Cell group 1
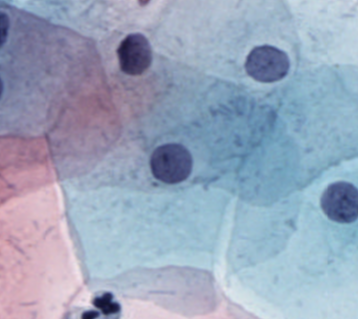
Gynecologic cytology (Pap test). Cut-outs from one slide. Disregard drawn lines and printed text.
The finding here is intermediate squamous cell(s).
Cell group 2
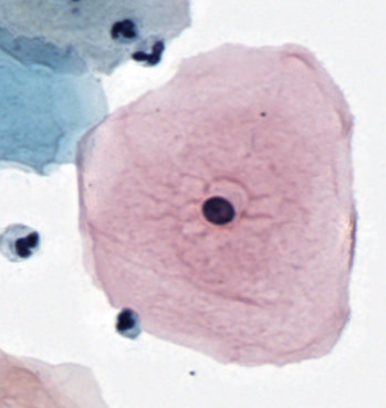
This shows superficial squamous cell(s).
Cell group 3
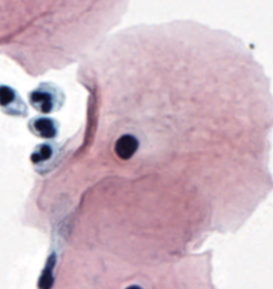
This shows superficial squamous cell(s).
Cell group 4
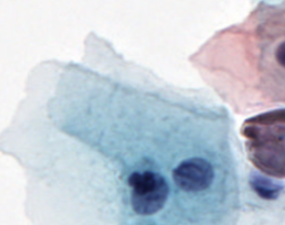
The finding here is intermediate squamous cell(s).
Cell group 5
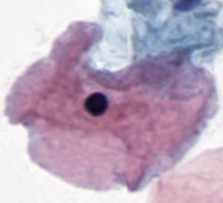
This shows superficial squamous cell(s).